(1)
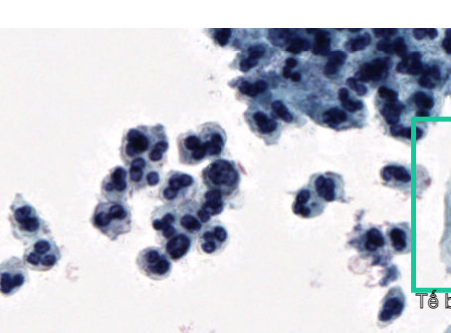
Pap test, light microscopy.
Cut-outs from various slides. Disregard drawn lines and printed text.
Finding: neutrophil(s)
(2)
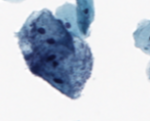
Finding: Gardnerella vaginalis
Category: organism
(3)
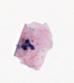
Finding: superficial squamous cell(s)
Category: normal cellular component
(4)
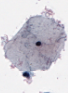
Finding: superficial squamous cell(s)
Category: normal cellular component
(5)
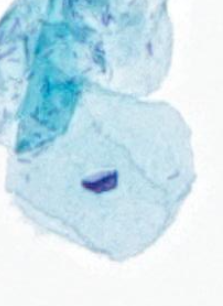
Finding: superficial squamous cell(s)
Category: normal cellular component
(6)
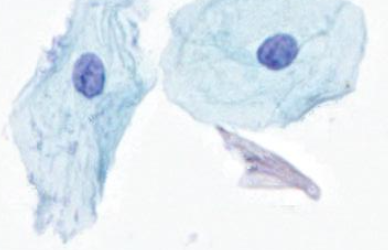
Finding: intermediate squamous cell(s)
Category: normal cellular component